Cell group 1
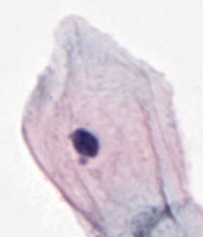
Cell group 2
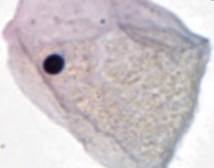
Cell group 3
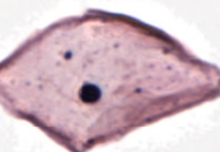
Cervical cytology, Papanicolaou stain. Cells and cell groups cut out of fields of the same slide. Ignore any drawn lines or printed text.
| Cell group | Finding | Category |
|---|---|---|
| 1 | superficial squamous cell(s) | normal cellular component |
| 2 | superficial squamous cell(s) | normal cellular component |
| 3 | superficial squamous cell(s) | normal cellular component |